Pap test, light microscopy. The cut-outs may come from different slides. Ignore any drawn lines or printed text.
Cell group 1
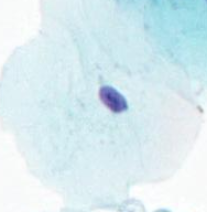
Seen here: superficial squamous cell(s) (category: normal cellular component).
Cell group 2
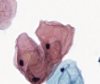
Seen here: superficial squamous cell(s) (category: normal cellular component).
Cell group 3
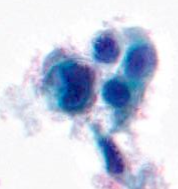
This shows HSIL.
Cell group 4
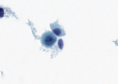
Read as parabasal cell(s).
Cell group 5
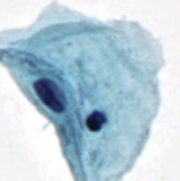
Superficial squamous cell(s). Category: normal cellular component.
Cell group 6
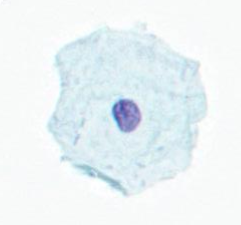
The finding here is intermediate squamous cell(s).
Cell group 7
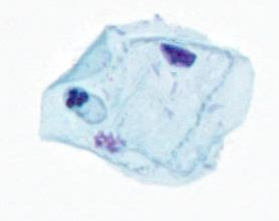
Read as superficial squamous cell(s).
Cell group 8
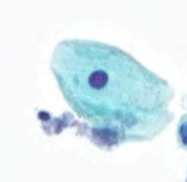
Seen here: superficial squamous cell(s) (category: normal cellular component).